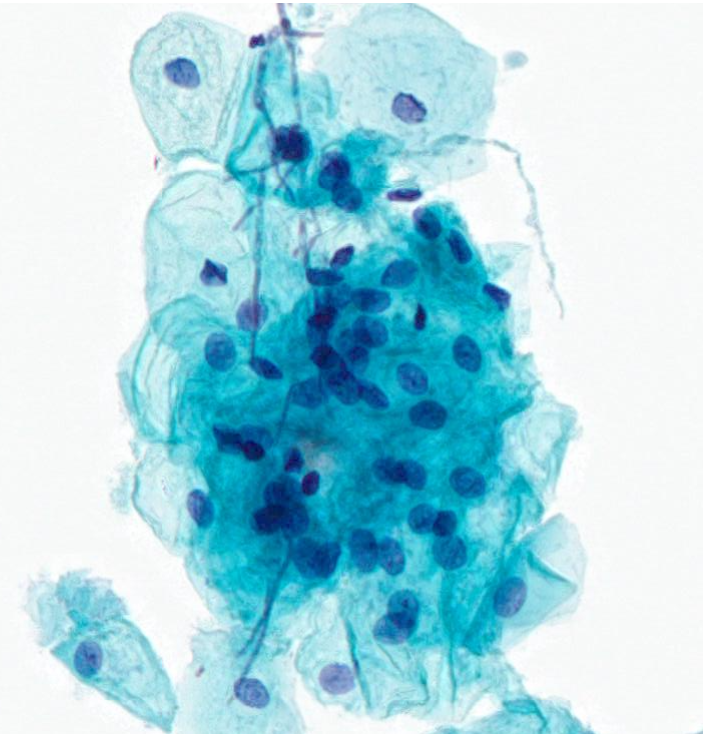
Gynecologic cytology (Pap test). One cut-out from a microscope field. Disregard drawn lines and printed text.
Finding: Candida spp.
Category: organism